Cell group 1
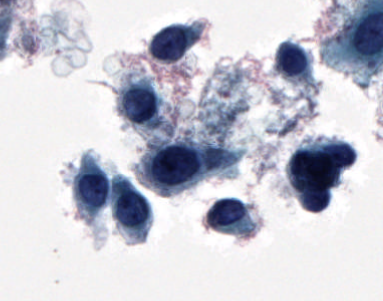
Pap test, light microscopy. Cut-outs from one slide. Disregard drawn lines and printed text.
Seen here: high-grade squamous intraepithelial lesion (HSIL) (category: epithelial cell abnormality, squamous).
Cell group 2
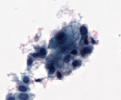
High-grade squamous intraepithelial lesion (HSIL). Category: epithelial cell abnormality, squamous.
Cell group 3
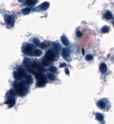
This shows squamous cell carcinoma.
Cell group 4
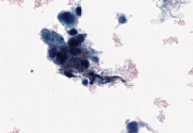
The finding here is squamous cell carcinoma.
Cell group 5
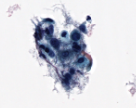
This shows squamous cell carcinoma.
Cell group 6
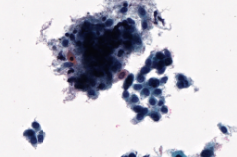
Read as ASC-H.